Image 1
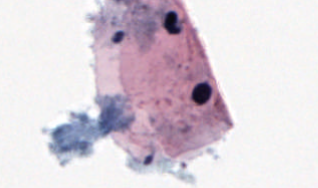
Cervical Pap test under the microscope.
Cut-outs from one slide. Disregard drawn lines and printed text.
{"finding": "superficial squamous cell(s)", "category": "normal cellular component"}
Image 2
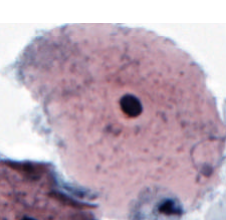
{"finding": "superficial squamous cell(s)", "category": "normal cellular component"}
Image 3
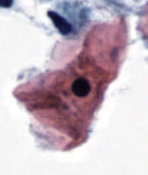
{"finding": "superficial squamous cell(s)", "category": "normal cellular component"}
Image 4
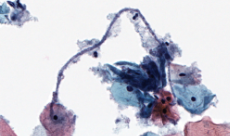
{"finding": "Candida spp.", "category": "organism"}